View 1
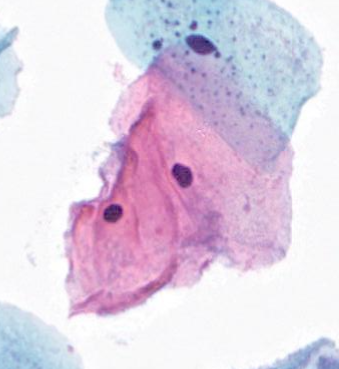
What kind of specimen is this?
Gynecologic cytology (Pap test).
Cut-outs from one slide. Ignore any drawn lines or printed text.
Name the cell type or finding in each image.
The finding here is superficial squamous cell(s).
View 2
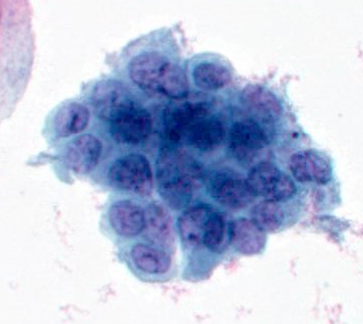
This shows HSIL.
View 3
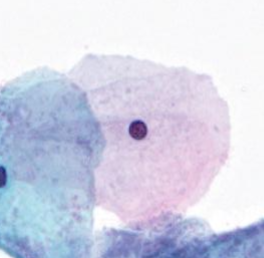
Interpretation: superficial squamous cell(s).
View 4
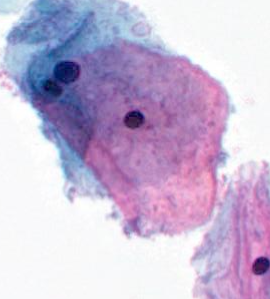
This shows Gardnerella vaginalis.
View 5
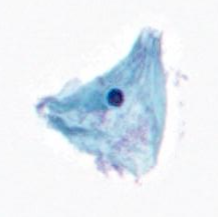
Interpretation: superficial squamous cell(s).
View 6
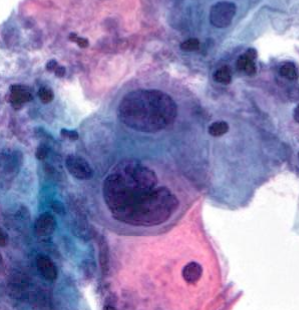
HSIL. Category: epithelial cell abnormality, squamous.
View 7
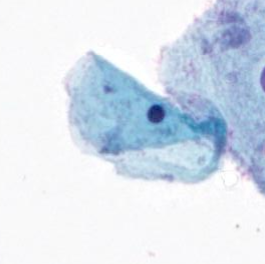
Superficial squamous cell(s).
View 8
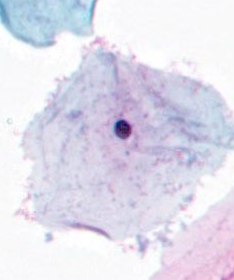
The finding here is superficial squamous cell(s).